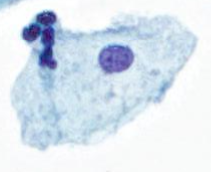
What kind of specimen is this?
Pap test, light microscopy.
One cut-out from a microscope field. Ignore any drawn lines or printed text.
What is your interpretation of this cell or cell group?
This shows intermediate squamous cell(s).